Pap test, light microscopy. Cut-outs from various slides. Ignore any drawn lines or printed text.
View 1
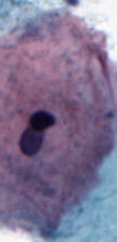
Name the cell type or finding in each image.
Gardnerella vaginalis. Category: organism.
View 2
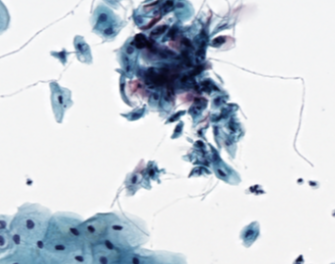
Seen here: fungal organisms morphologically consistent with Candida spp. (category: organism).